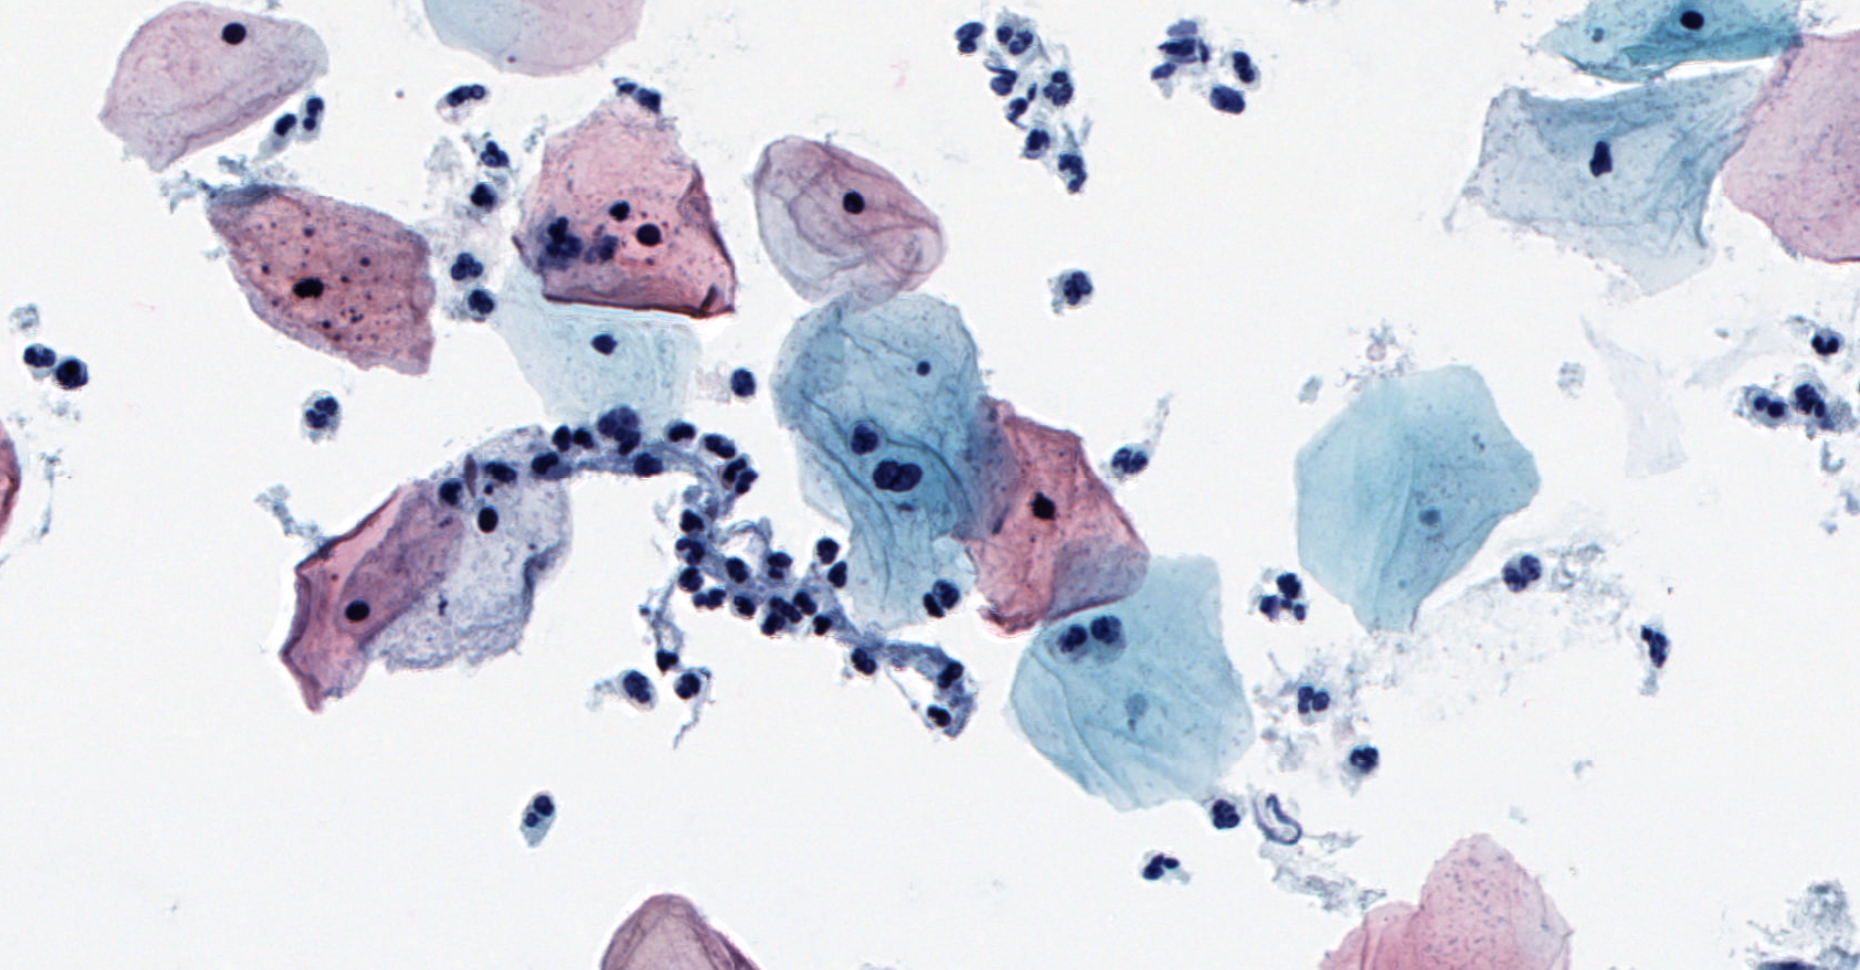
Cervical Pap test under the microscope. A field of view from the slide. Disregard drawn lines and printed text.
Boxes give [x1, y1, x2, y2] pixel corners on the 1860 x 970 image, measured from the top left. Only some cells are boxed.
Superficial squamous cell(s) at [68, 0, 450, 390]
Neutrophil(s) at [647, 499, 999, 755]
Superficial squamous cell(s) at [739, 119, 962, 316]
Neutrophil(s) at [942, 1, 1128, 209]
Neutrophil(s) at [1243, 547, 1396, 801]
Neutrophil(s) at [1416, 499, 1713, 733]
Superficial squamous cell(s) at [1447, 21, 1788, 292]
Neutrophil(s) at [1716, 289, 1860, 499]